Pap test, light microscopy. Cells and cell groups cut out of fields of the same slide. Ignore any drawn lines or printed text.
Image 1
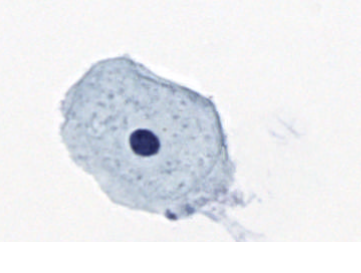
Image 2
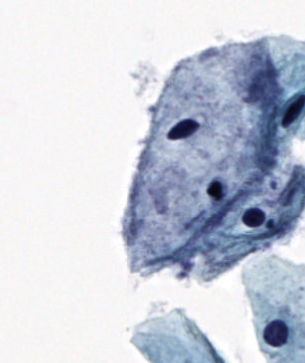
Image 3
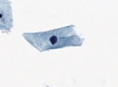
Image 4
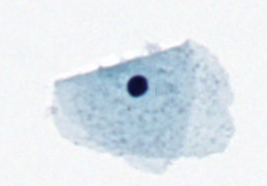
{"image_1": "intermediate squamous cell(s)", "image_2": "Gardnerella vaginalis", "image_3": "intermediate squamous cell(s)", "image_4": "superficial squamous cell(s)"}